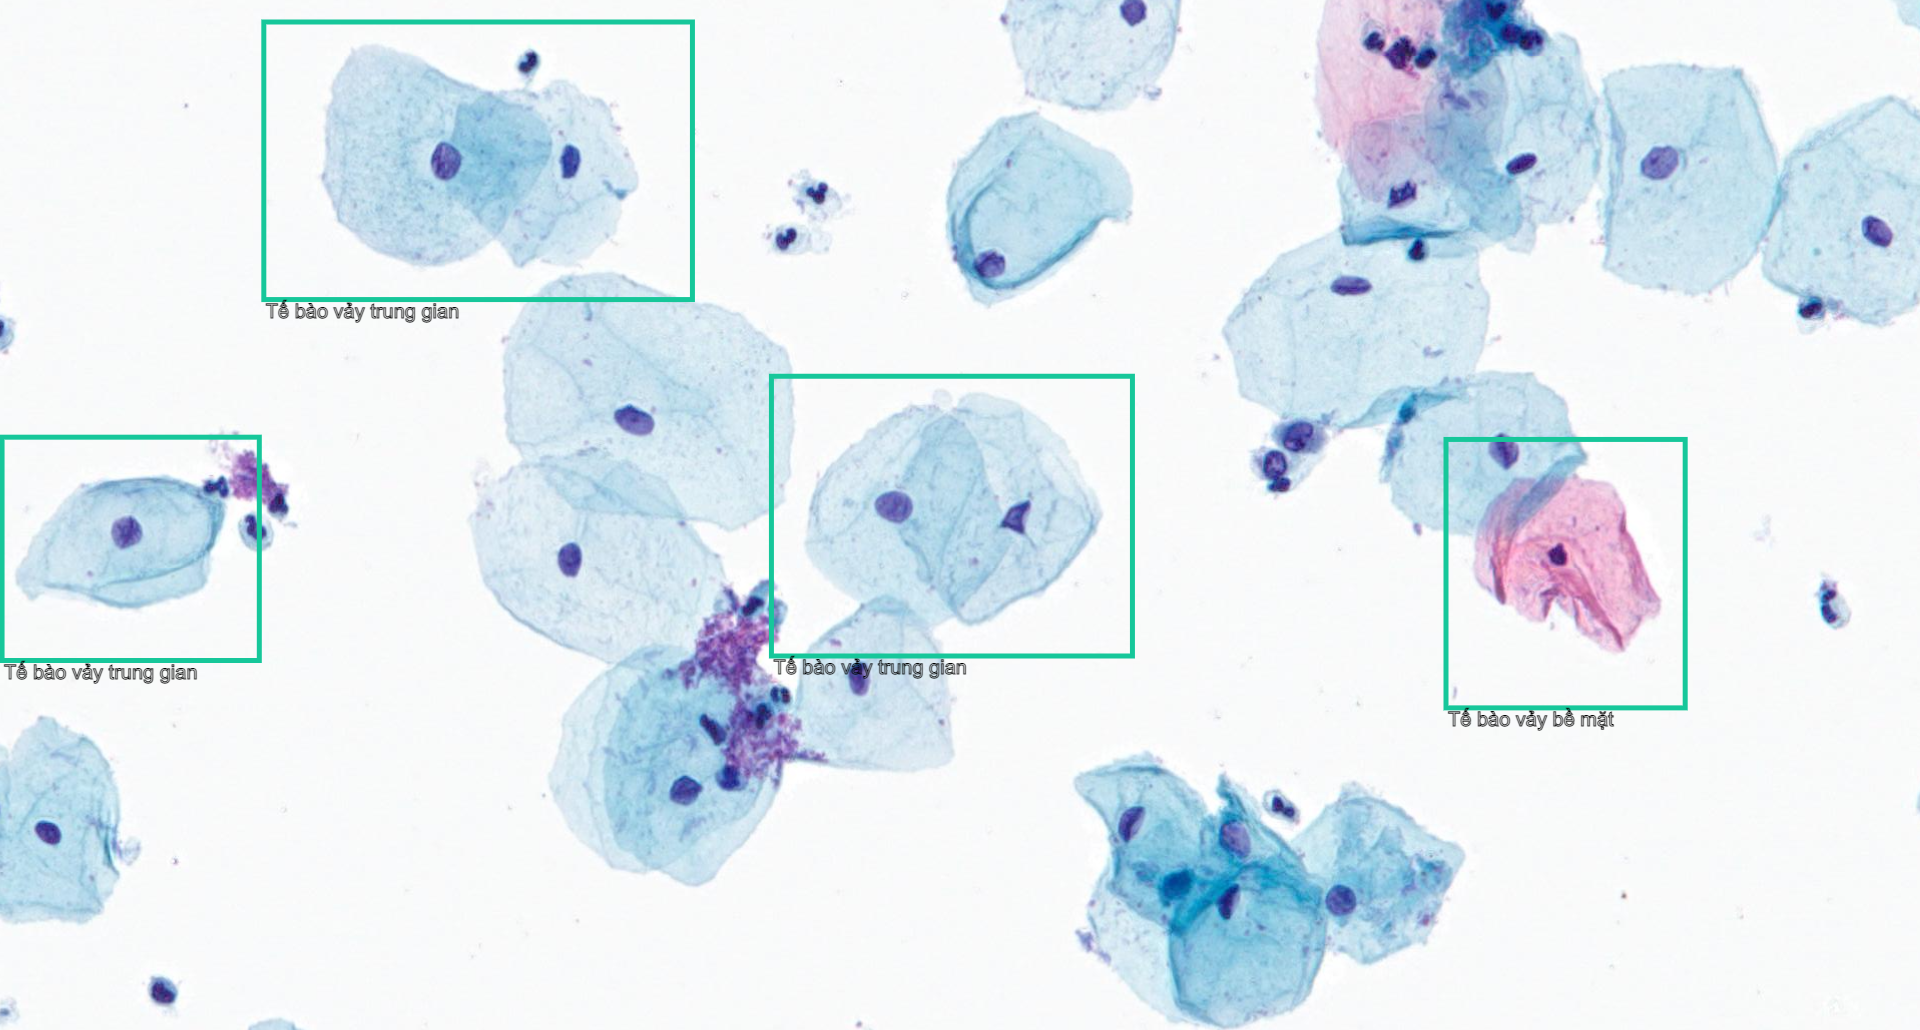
Gynecologic cytology (Pap test).
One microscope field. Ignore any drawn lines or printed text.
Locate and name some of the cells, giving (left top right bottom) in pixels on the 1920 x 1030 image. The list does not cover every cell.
Intermediate squamous cell(s) at (2 437 259 661)
Intermediate squamous cell(s) at (264 22 692 300)
Intermediate squamous cell(s) at (771 376 1132 656)
Intermediate squamous cell(s) at (914 33 1178 331)
Intermediate squamous cell(s) at (1017 721 1493 1030)
Superficial squamous cell(s) at (1446 439 1685 708)
Intermediate squamous cell(s) at (1568 40 1821 327)